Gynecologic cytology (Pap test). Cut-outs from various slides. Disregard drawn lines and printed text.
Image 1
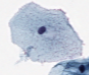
The finding here is intermediate squamous cell(s).
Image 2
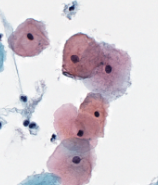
Read as superficial squamous cell(s).
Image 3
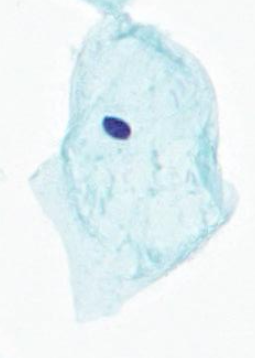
Read as superficial squamous cell(s).
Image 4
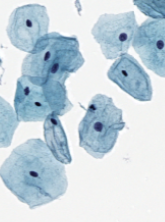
This shows intermediate squamous cell(s).
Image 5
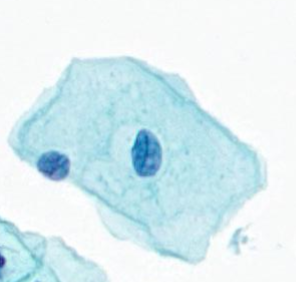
Interpretation: intermediate squamous cell(s).